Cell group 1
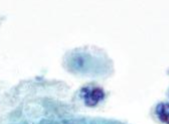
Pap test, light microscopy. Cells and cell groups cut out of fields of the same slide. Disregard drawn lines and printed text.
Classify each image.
Trichomonas vaginalis. Category: organism.
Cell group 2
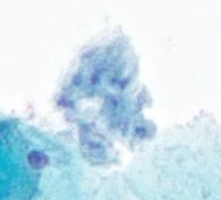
Read as Trichomonas vaginalis.
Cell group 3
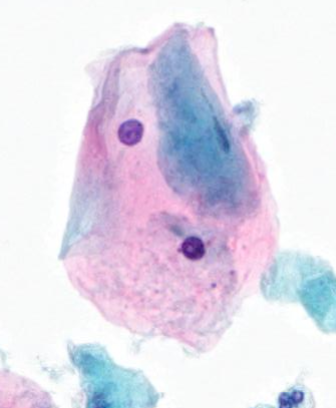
This shows superficial squamous cell(s).
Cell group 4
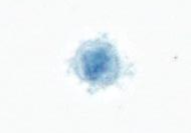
Trichomonas vaginalis.
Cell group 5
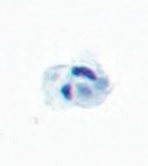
The finding here is Trichomonas vaginalis.
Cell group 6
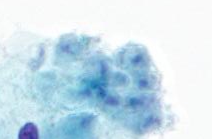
Seen here: Trichomonas vaginalis (category: organism).
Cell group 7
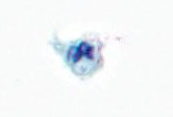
Polymorphonuclear neutrophil(s).
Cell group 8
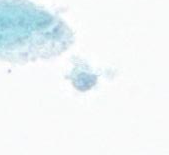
Seen here: Trichomonas vaginalis (category: organism).